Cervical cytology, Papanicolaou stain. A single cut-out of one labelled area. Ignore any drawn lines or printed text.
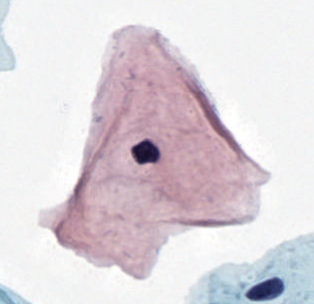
Finding: superficial squamous cell(s)
Category: normal cellular component